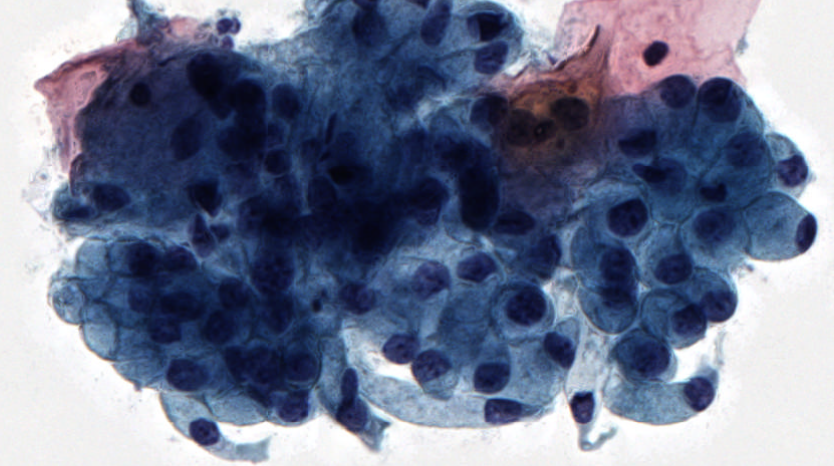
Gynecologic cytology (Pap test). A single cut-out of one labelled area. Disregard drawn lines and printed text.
Interpretation: endocervical glandular cell(s).